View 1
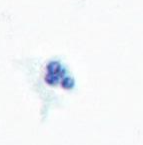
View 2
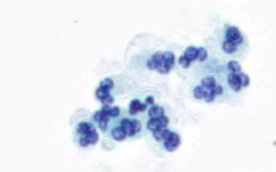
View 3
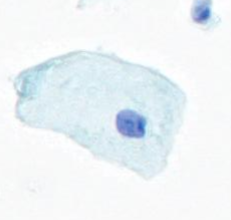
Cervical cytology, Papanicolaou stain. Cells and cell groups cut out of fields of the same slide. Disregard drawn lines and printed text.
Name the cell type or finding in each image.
View 1: polymorphonuclear neutrophil(s)
View 2: polymorphonuclear neutrophil(s)
View 3: intermediate squamous cell(s)